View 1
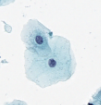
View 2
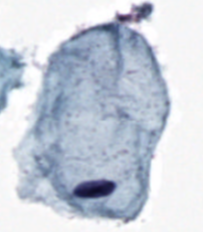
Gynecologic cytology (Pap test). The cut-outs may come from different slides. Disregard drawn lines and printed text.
View 1: intermediate squamous cell(s)
View 2: intermediate squamous cell(s)